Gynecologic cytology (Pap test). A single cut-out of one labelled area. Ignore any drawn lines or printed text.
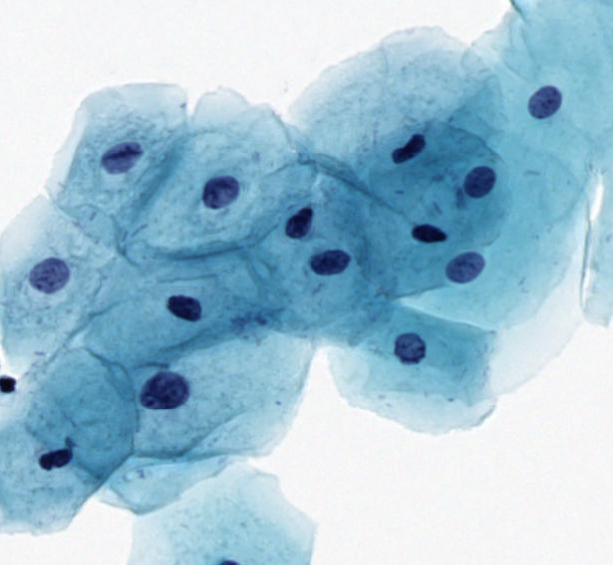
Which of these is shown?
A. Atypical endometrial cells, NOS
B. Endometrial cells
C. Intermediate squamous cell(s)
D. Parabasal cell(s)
C. Intermediate squamous cell(s)